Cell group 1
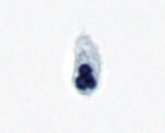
Gynecologic cytology (Pap test).
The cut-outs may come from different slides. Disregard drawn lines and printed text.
This shows polymorphonuclear neutrophil(s).
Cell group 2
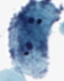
Seen here: shift in flora suggestive of bacterial vaginosis (category: organism).
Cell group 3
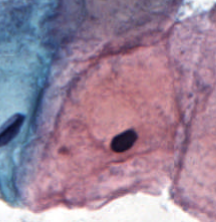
Interpretation: superficial squamous cell(s).
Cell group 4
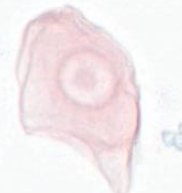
This shows superficial squamous cell(s).
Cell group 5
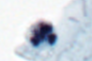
Interpretation: polymorphonuclear neutrophil(s).
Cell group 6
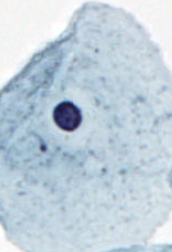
Intermediate squamous cell(s).
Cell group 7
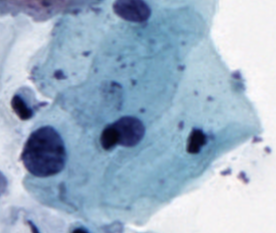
Interpretation: atypical squamous cells of undetermined significance (ASC-US).
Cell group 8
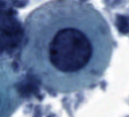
Interpretation: parabasal cell(s).